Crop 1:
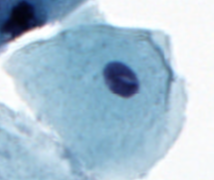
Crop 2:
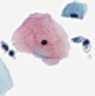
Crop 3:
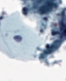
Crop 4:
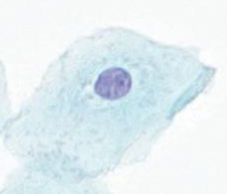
Gynecologic cytology (Pap test).
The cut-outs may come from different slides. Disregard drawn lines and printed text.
{"crop_1": "intermediate squamous cell(s)", "crop_2": "superficial squamous cell(s)", "crop_3": "superficial squamous cell(s)", "crop_4": "squamous cell(s) with a perinuclear halo"}